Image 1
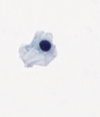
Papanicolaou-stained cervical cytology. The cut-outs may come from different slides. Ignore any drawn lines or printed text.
{"finding": "superficial squamous cell(s)", "category": "normal cellular component"}
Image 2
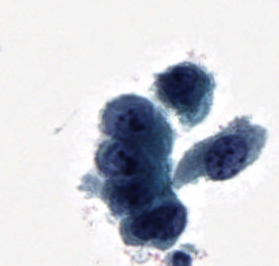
{"finding": "HSIL", "category": "epithelial cell abnormality, squamous"}
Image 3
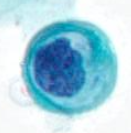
{"finding": "HSIL", "category": "epithelial cell abnormality, squamous"}